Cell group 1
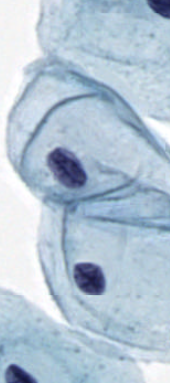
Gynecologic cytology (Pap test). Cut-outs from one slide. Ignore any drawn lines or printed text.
The finding here is intermediate squamous cell(s).
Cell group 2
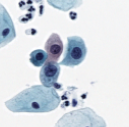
This shows squamous metaplasia.
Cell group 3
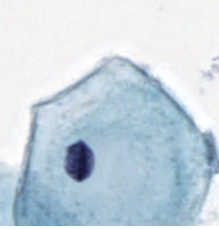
This shows intermediate squamous cell(s).
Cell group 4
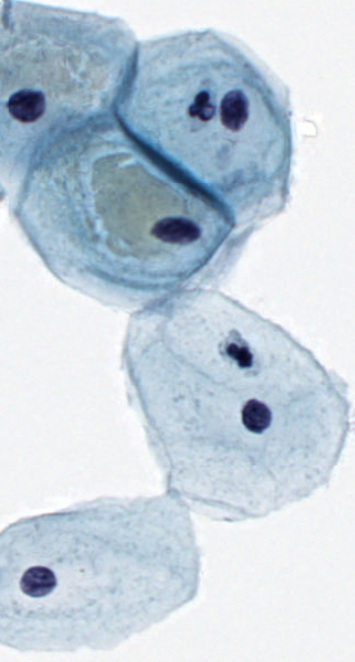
Interpretation: intermediate squamous cell(s).
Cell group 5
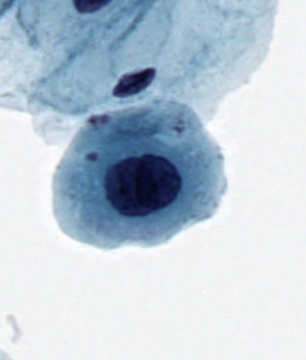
Seen here: ASC-US (category: epithelial cell abnormality, squamous).
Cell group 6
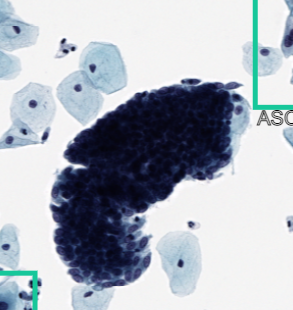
Read as endocervical cell(s).